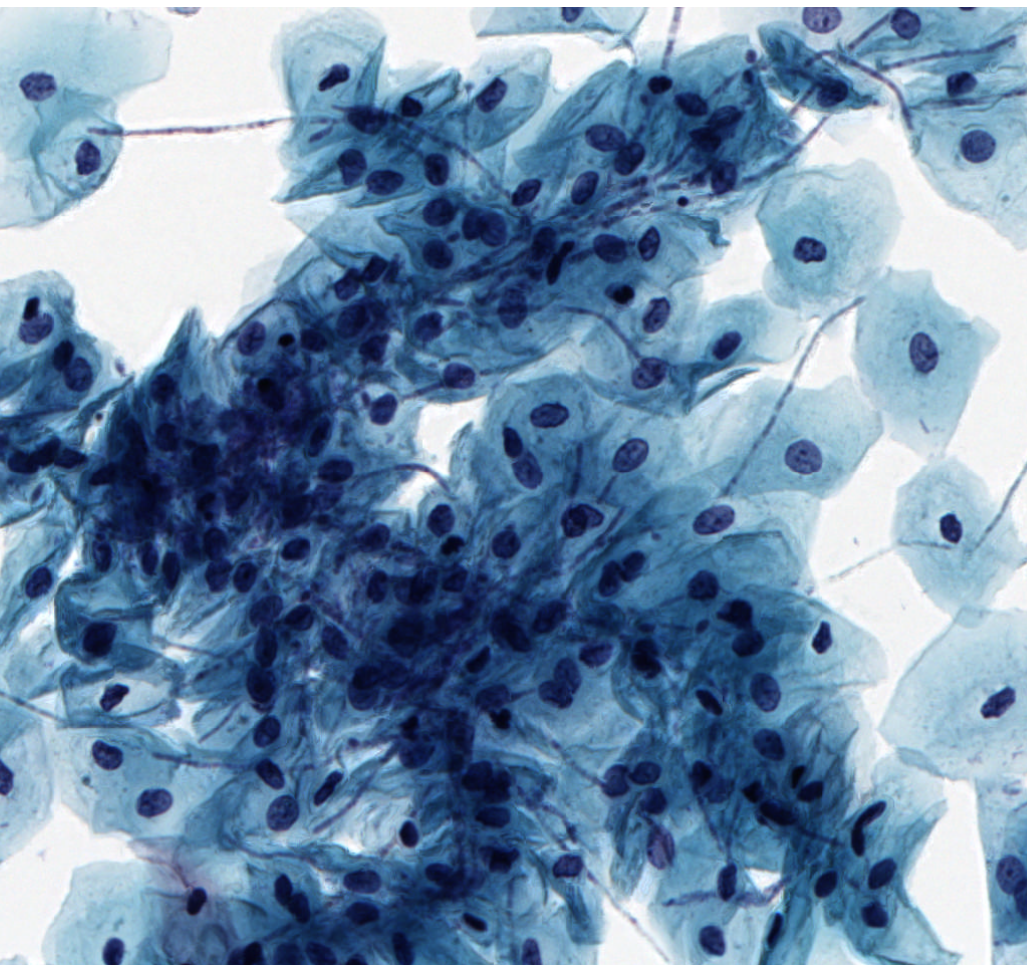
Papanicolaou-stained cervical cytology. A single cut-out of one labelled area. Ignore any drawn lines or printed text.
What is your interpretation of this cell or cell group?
Seen here: Candida spp. (category: organism).